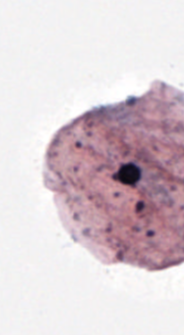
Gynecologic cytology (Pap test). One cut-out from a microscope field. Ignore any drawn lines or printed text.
Superficial squamous cell(s).